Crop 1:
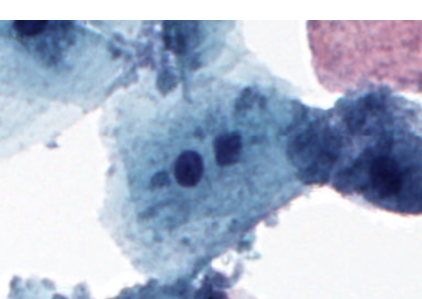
Cervical cytology, Papanicolaou stain.
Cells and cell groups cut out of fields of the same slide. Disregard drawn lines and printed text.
Gardnerella vaginalis.
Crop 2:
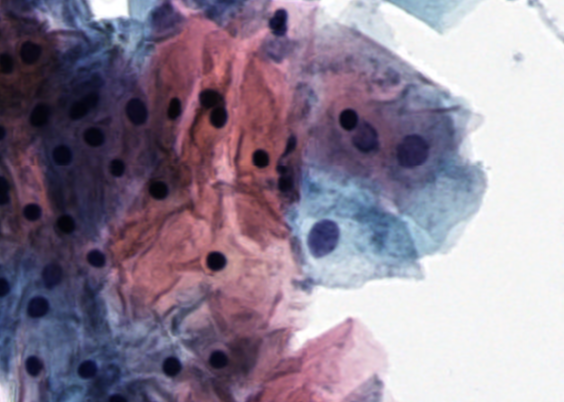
Read as Gardnerella vaginalis.